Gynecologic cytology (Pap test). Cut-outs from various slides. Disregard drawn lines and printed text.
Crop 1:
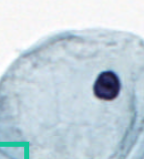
This shows superficial squamous cell(s).
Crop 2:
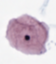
Seen here: superficial squamous cell(s) (category: normal cellular component).
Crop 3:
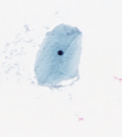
This shows superficial squamous cell(s).